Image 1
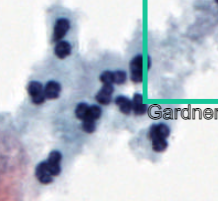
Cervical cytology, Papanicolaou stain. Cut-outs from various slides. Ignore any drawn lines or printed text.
Read as neutrophil(s).
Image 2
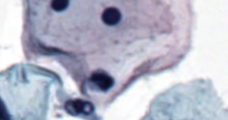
This shows superficial squamous cell(s).
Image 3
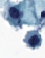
Read as HSIL.
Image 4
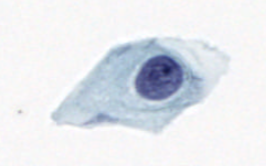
The finding here is parabasal cell(s).
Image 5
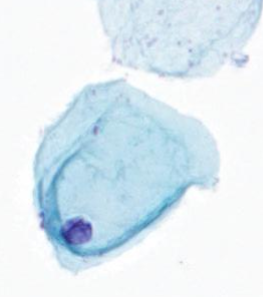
Read as intermediate squamous cell(s).
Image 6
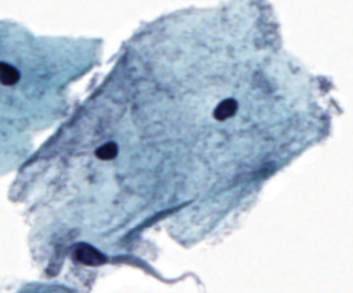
This shows Gardnerella vaginalis (shift in flora suggestive of bacterial vaginosis).